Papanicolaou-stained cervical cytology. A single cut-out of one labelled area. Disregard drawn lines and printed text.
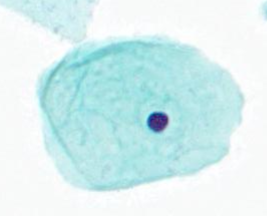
Finding: superficial squamous cell(s)
Category: normal cellular component